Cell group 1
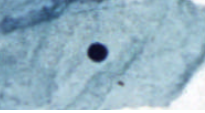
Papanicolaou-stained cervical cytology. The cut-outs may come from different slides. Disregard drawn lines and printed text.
Finding: superficial squamous cell(s)
Category: normal cellular component
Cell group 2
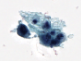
Finding: high-grade squamous intraepithelial lesion (HSIL)
Category: epithelial cell abnormality, squamous
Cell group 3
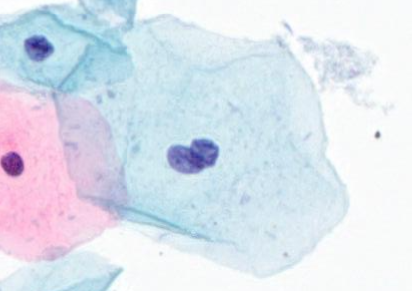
Finding: intermediate squamous cell(s)
Category: normal cellular component